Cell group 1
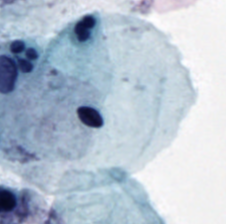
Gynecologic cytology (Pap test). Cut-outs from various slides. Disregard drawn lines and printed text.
Superficial squamous cell(s).
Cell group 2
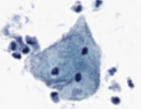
Gardnerella vaginalis. Category: organism.
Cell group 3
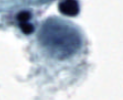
Interpretation: Trichomonas vaginalis.
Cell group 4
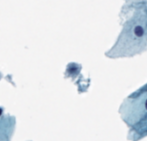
This shows Trichomonas vaginalis.
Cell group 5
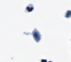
Seen here: Trichomonas vaginalis (category: organism).